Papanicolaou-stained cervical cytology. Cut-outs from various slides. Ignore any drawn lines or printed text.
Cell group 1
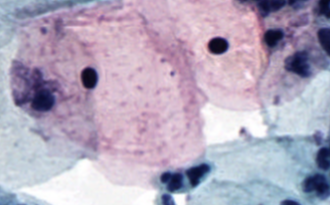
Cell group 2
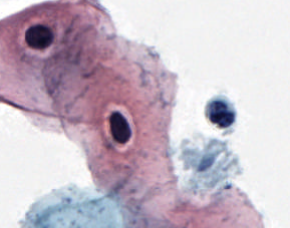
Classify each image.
Cell group 1: superficial squamous cell(s)
Cell group 2: squamous cell(s) with a perinuclear halo